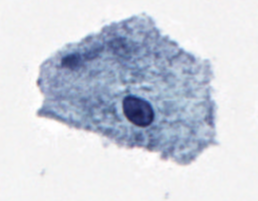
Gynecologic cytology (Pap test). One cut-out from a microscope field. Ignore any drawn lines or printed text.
Intermediate squamous cell(s).